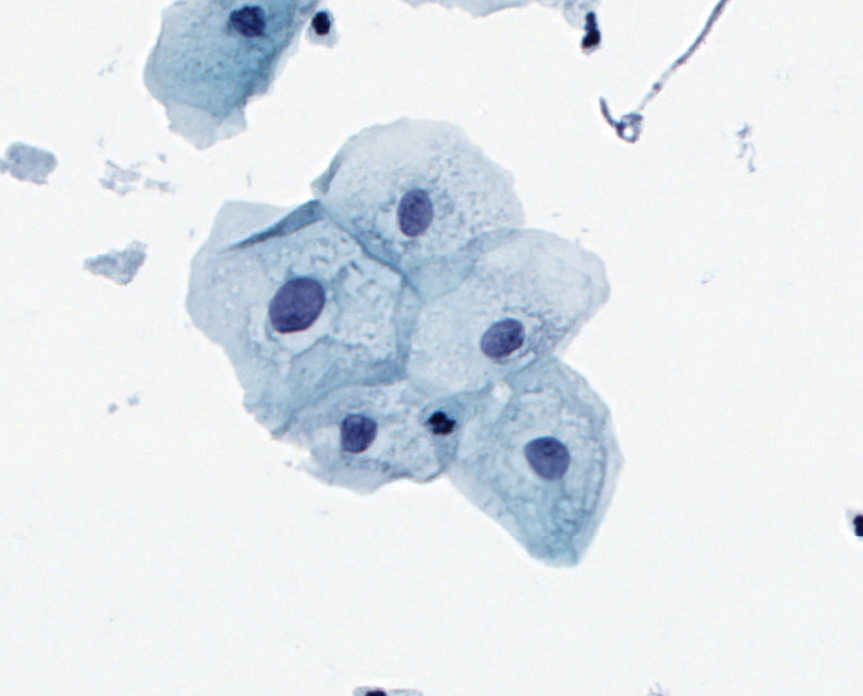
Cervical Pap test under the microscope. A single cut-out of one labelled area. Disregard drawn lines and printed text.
Interpretation: intermediate squamous cell(s).